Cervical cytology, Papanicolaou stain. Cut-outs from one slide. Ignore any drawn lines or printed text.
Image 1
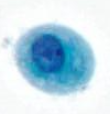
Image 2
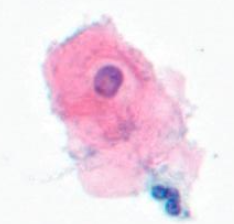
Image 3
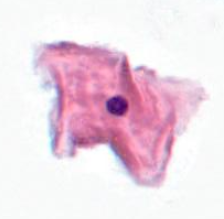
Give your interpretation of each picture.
Image 1: parabasal cell(s)
Image 2: keratotic change
Image 3: superficial squamous cell(s)